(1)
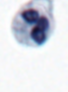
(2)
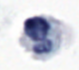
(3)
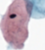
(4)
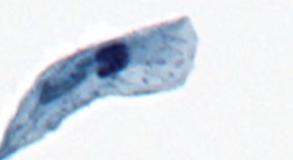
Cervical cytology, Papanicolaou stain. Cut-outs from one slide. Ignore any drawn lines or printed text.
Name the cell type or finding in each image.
Image 1: neutrophil(s)
Image 2: neutrophil(s)
Image 3: superficial squamous cell(s)
Image 4: superficial squamous cell(s)